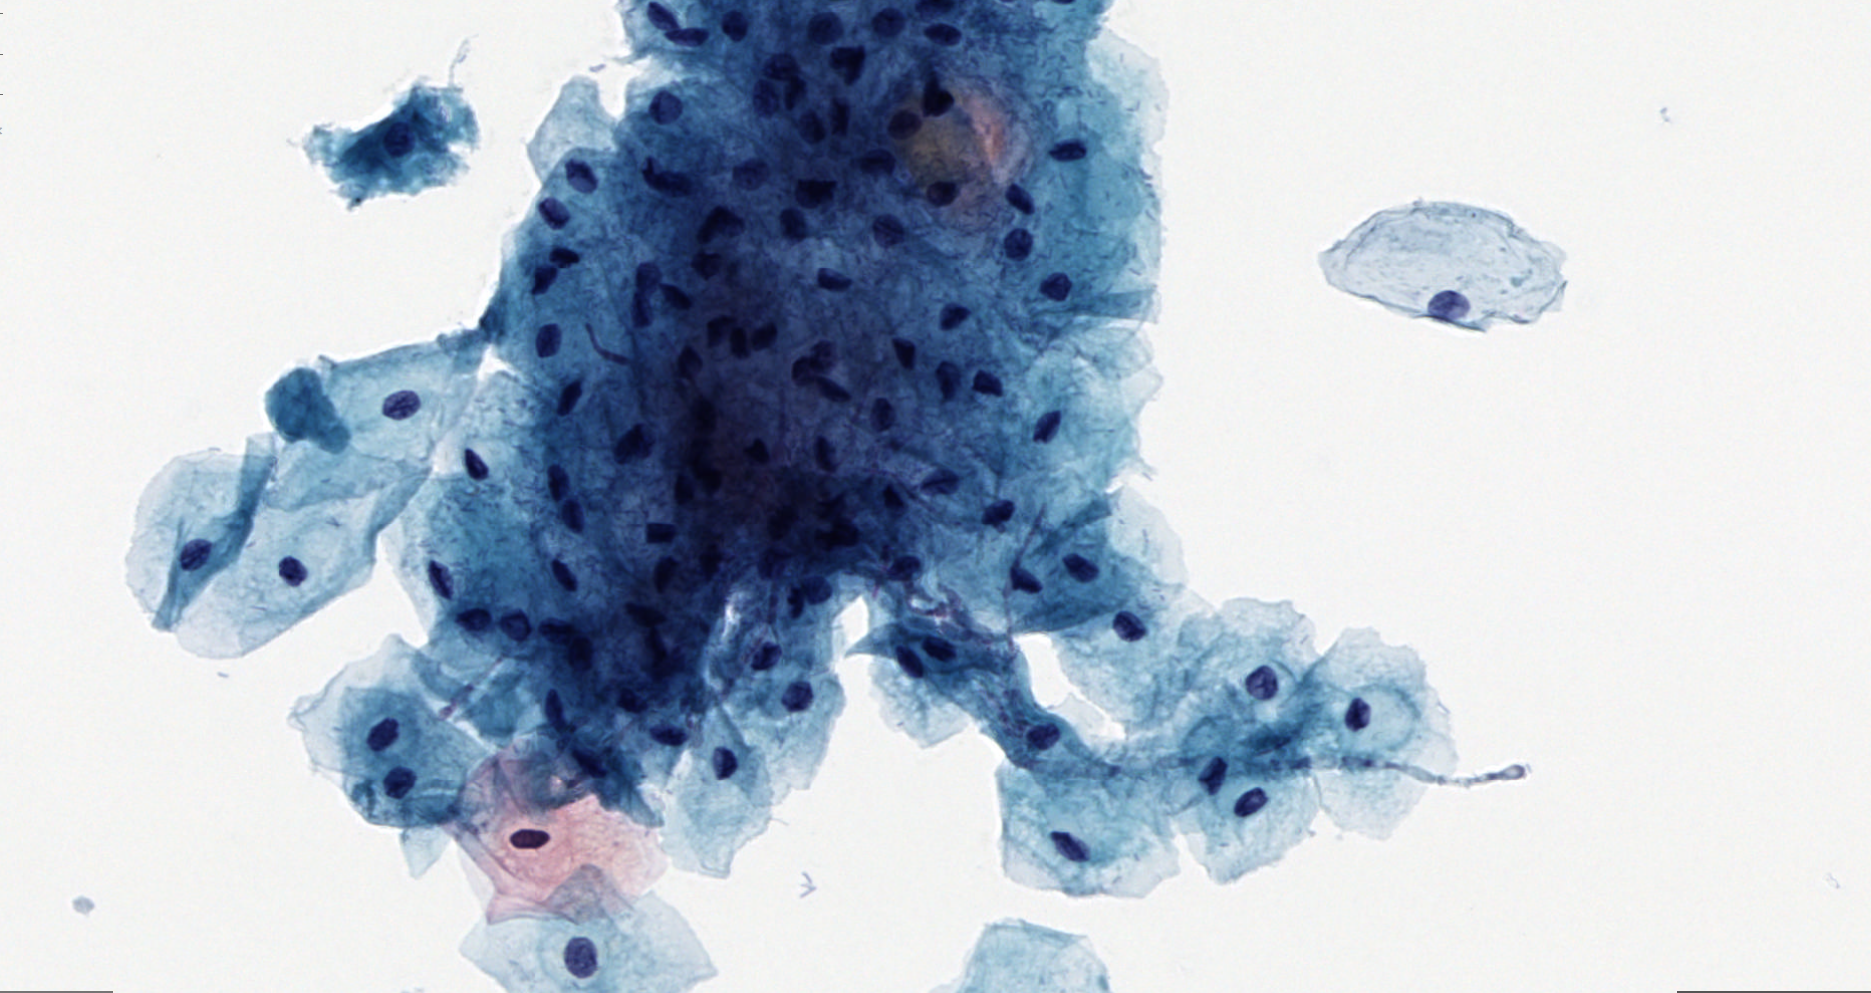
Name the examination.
Cervical Pap test under the microscope.
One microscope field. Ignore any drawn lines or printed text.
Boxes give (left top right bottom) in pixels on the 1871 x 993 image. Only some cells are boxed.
1. Superficial squamous cell(s): (436 731 711 934)
2. Fungal organisms morphologically consistent with Candida spp.: (861 464 1617 866)
3. Intermediate squamous cell(s): (1282 149 1660 375)